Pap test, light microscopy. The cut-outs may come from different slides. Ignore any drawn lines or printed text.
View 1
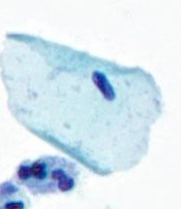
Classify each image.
This shows superficial squamous cell(s).
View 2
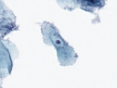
This shows squamous cell(s) with a perinuclear halo.
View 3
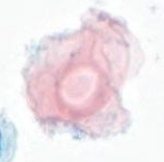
Superficial squamous cell(s). Category: normal cellular component.
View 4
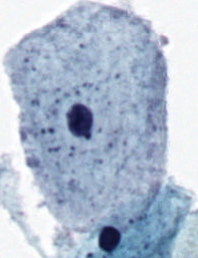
The finding here is shift in flora suggestive of bacterial vaginosis.
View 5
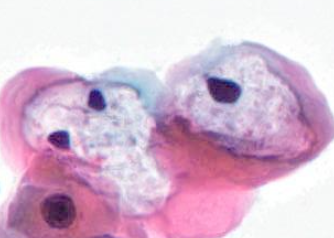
This shows LSIL.